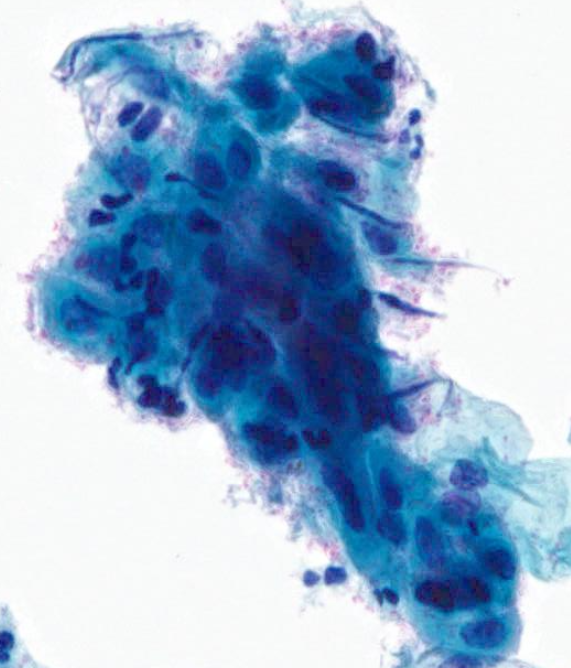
Papanicolaou-stained cervical cytology.
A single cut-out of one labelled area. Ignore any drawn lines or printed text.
Seen here: squamous metaplasia (category: non-neoplastic finding).